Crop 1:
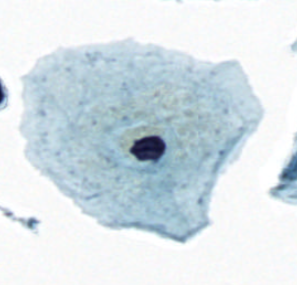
Cervical cytology, Papanicolaou stain.
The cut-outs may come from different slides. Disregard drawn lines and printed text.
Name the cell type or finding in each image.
The finding here is intermediate squamous cell(s).
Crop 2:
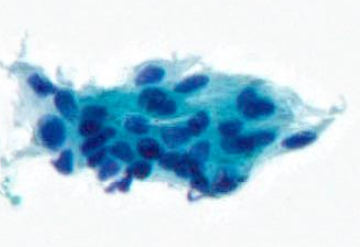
The finding here is squamous metaplasia.
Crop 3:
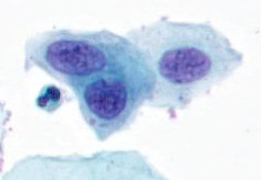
Atypical squamous cells, cannot exclude HSIL (ASC-H). Category: epithelial cell abnormality, squamous.
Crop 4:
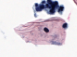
Superficial squamous cell(s).